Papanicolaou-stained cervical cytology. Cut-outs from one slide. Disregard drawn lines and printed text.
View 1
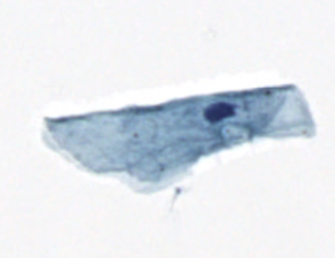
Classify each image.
Superficial squamous cell(s).
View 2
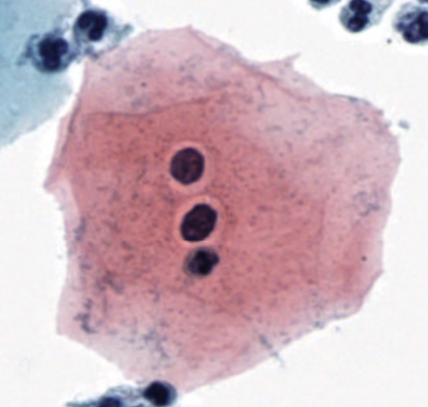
Superficial squamous cell(s).
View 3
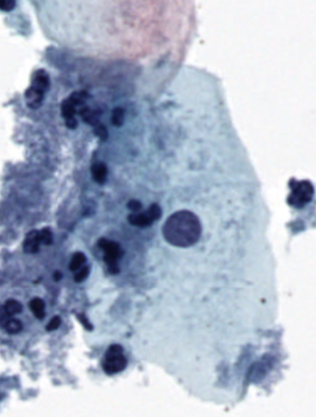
Intermediate squamous cell(s). Category: normal cellular component.
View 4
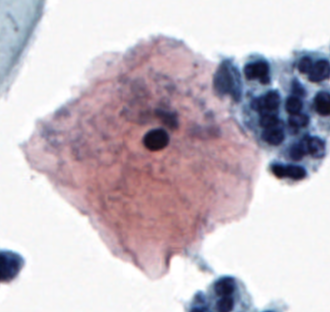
Interpretation: superficial squamous cell(s).
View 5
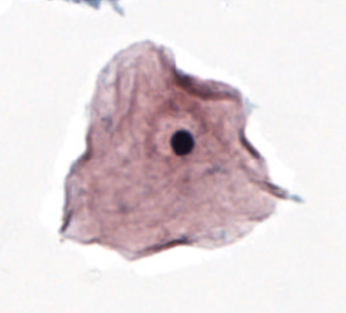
The finding here is superficial squamous cell(s).
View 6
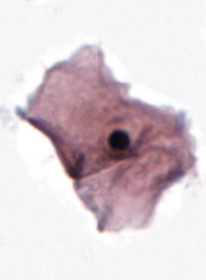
Superficial squamous cell(s).
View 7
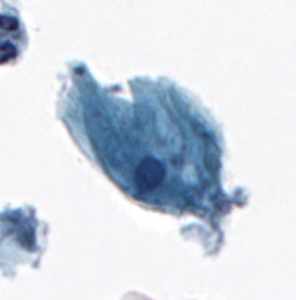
Intermediate squamous cell(s).
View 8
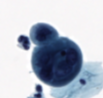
The finding here is cellular changes consistent with herpes simplex virus.